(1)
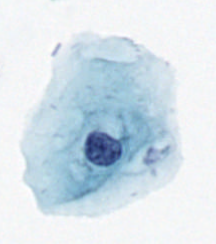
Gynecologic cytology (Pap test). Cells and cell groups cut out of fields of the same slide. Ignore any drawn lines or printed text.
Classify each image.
Interpretation: intermediate squamous cell(s).
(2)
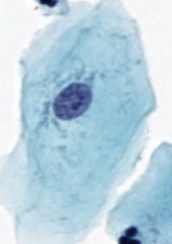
Intermediate squamous cell(s).
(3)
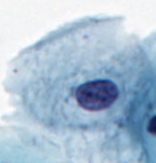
Intermediate squamous cell(s).
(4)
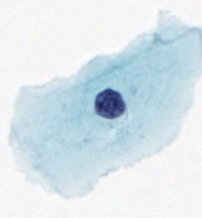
Seen here: intermediate squamous cell(s) (category: normal cellular component).
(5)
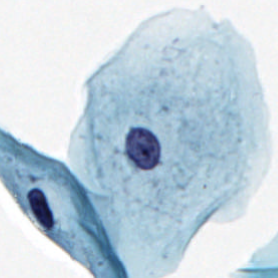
Intermediate squamous cell(s).
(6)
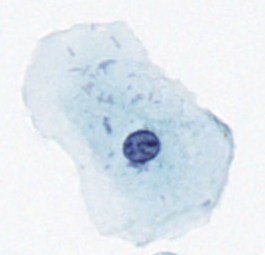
Seen here: intermediate squamous cell(s) (category: normal cellular component).
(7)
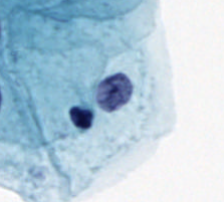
Seen here: intermediate squamous cell(s) (category: normal cellular component).
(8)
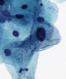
Squamous cell(s) with repair.